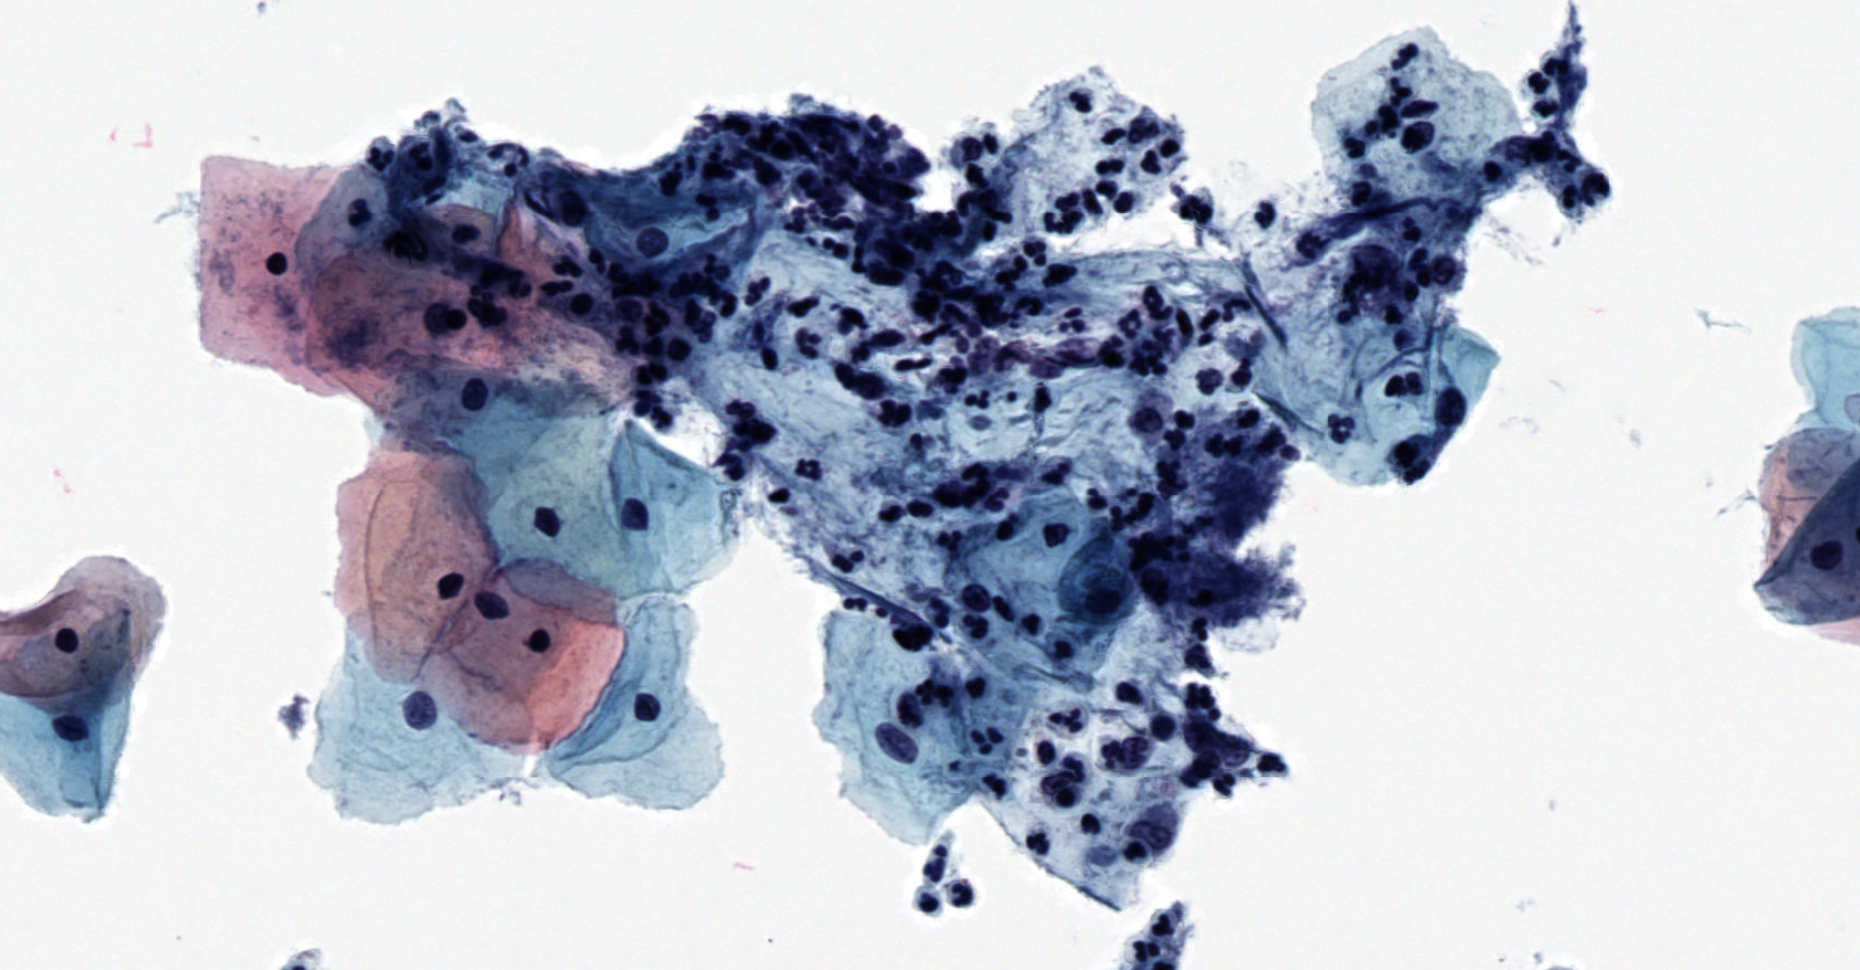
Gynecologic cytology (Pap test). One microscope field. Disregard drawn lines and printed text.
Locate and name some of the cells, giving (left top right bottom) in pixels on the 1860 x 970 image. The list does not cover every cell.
Intermediate squamous cell(s) at (0 523 183 897)
Superficial squamous cell(s) at (142 136 470 403)
Intermediate squamous cell(s) at (559 394 859 602)
Squamous cell(s) with repair at (974 504 1237 692)
Intermediate squamous cell(s) at (1307 5 1595 246)
Squamous cell(s) with repair at (1380 346 1511 475)